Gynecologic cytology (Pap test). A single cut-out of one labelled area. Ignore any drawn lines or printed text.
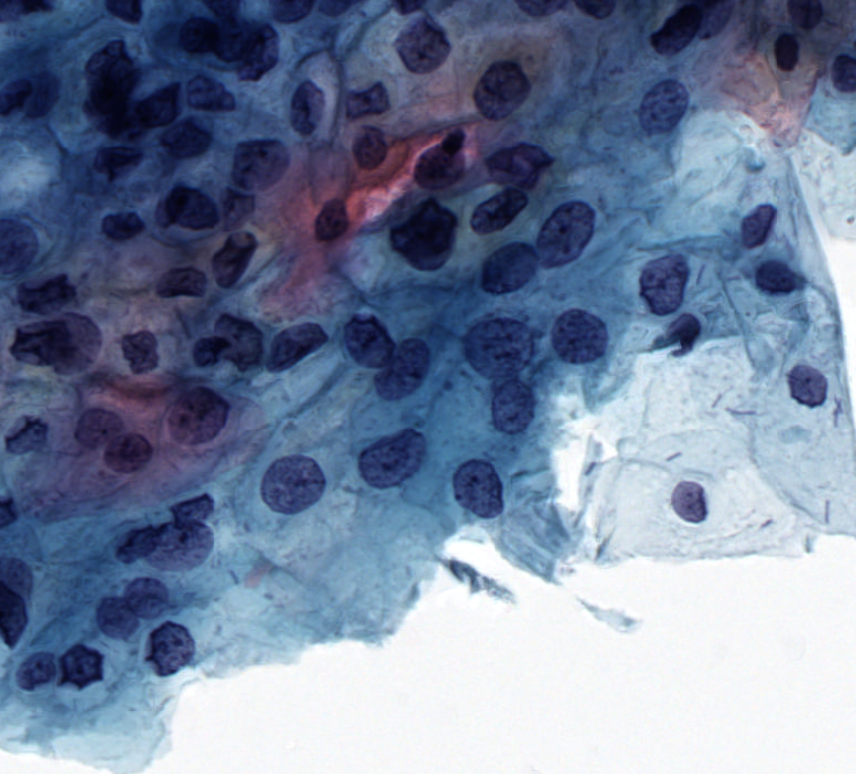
The finding here is LSIL.